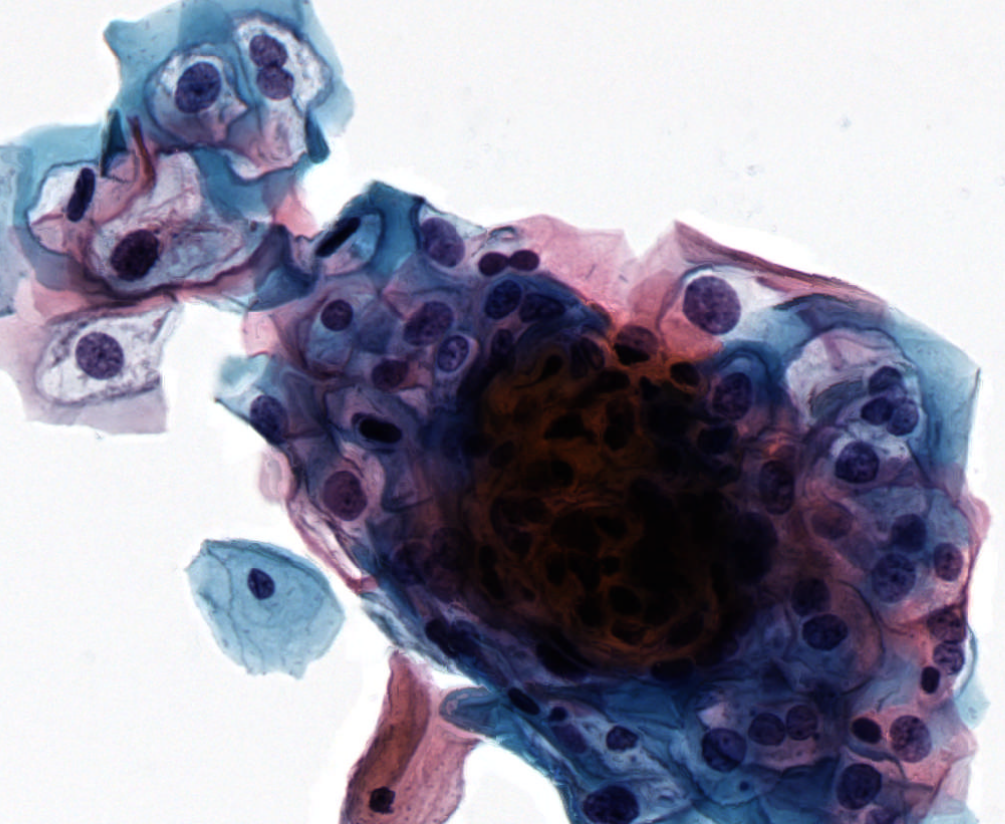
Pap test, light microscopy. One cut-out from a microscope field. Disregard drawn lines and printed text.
The finding here is low-grade squamous intraepithelial lesion (LSIL).